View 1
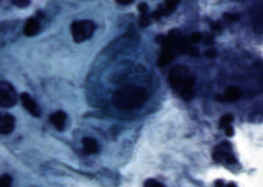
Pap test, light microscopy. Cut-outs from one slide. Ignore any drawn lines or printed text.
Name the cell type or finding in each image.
The finding here is squamous cell(s) with repair.
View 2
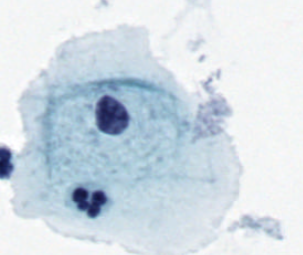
The finding here is intermediate squamous cell(s).
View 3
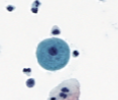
Squamous metaplasia.
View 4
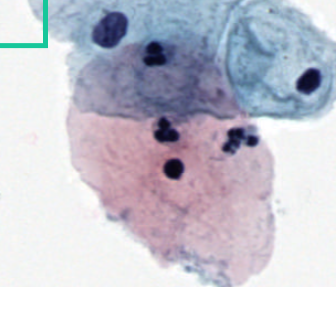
The finding here is superficial squamous cell(s).